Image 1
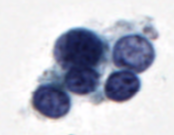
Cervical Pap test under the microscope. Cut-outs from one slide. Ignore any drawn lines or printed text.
Interpretation: HSIL.
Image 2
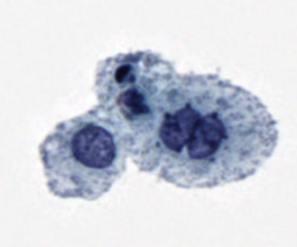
Interpretation: ASC-H.
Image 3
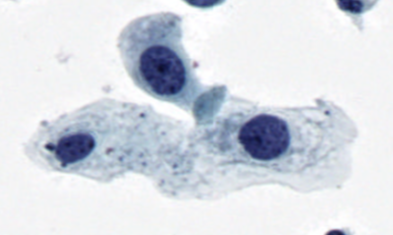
ASC-US. Category: epithelial cell abnormality, squamous.
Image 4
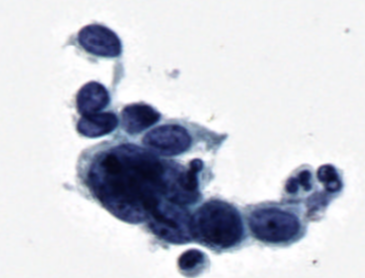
This shows HSIL.